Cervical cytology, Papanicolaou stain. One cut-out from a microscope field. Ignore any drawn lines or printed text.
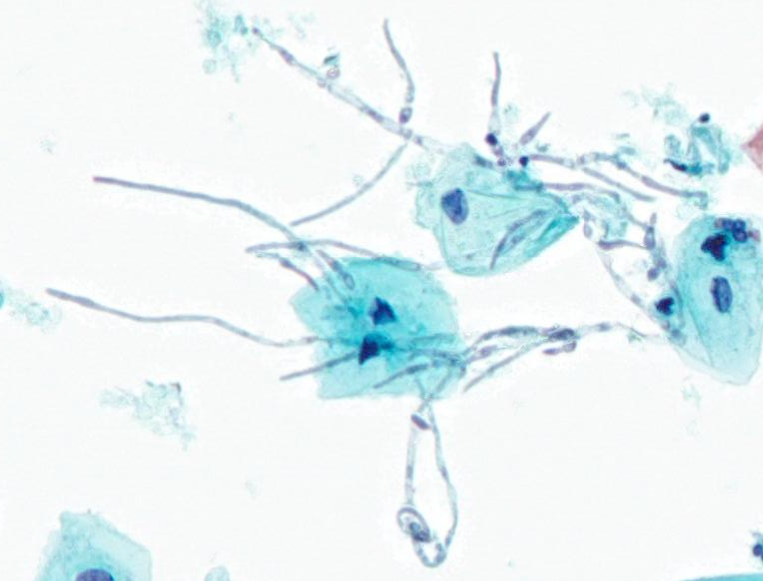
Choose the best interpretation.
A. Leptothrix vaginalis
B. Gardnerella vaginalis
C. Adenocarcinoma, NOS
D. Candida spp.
D. Candida spp.